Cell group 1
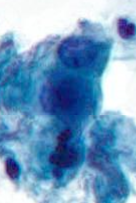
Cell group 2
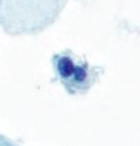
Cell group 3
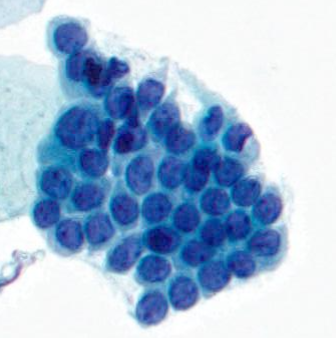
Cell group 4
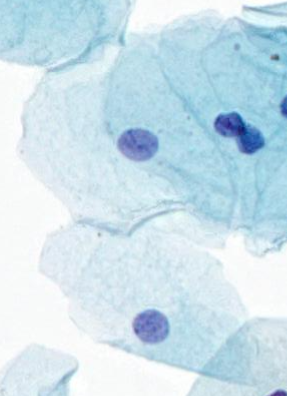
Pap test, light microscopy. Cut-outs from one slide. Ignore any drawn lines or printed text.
Cell group 1: endocervical cell(s)
Cell group 2: neutrophil(s)
Cell group 3: endocervical cell(s)
Cell group 4: intermediate squamous cell(s)